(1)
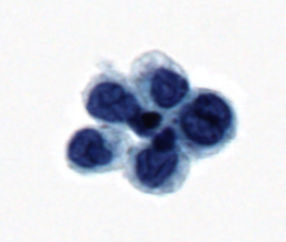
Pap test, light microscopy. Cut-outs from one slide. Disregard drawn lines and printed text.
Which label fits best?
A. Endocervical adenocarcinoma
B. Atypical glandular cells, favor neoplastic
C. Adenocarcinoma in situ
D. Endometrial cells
A. Endocervical adenocarcinoma
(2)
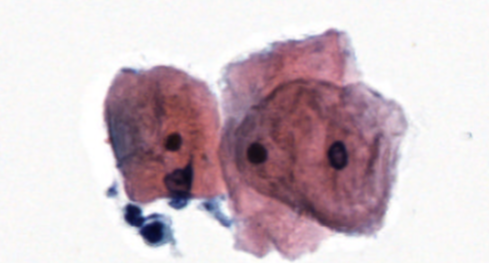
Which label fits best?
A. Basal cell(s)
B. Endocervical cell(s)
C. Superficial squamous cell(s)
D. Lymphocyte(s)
C. Superficial squamous cell(s)